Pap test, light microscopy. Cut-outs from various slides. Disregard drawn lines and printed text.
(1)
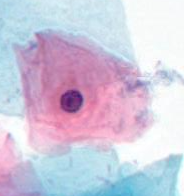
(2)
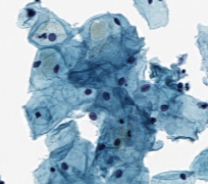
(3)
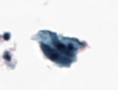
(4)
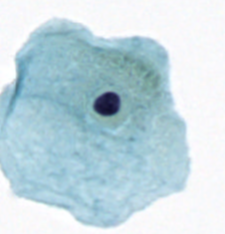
Image 1: superficial squamous cell(s)
Image 2: intermediate squamous cell(s)
Image 3: endocervical glandular cell(s)
Image 4: superficial squamous cell(s)